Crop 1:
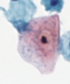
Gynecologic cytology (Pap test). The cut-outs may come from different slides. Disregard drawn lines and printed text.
Finding: superficial squamous cell(s)
Category: normal cellular component
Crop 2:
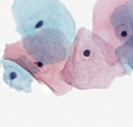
Finding: superficial squamous cell(s)
Category: normal cellular component
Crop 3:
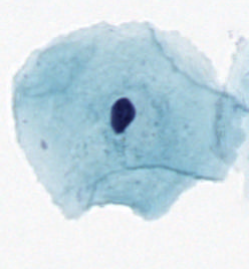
Finding: superficial squamous cell(s)
Category: normal cellular component
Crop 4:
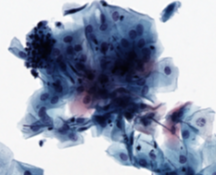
Finding: fungal organisms morphologically consistent with Candida spp.
Category: organism
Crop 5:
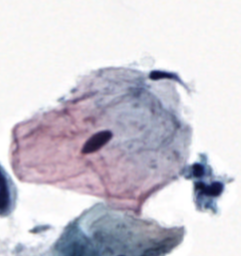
Finding: superficial squamous cell(s)
Category: normal cellular component
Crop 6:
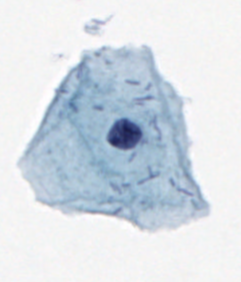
Finding: intermediate squamous cell(s)
Category: normal cellular component
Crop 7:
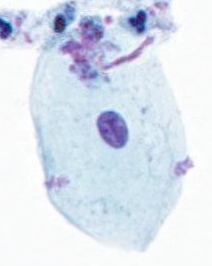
Finding: intermediate squamous cell(s)
Category: normal cellular component
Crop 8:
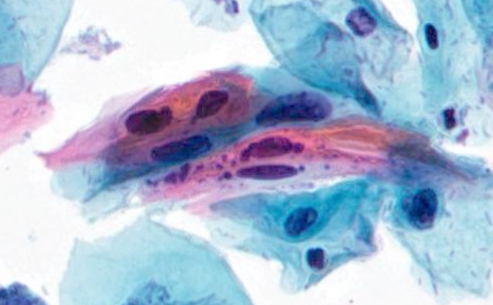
Finding: LSIL
Category: epithelial cell abnormality, squamous